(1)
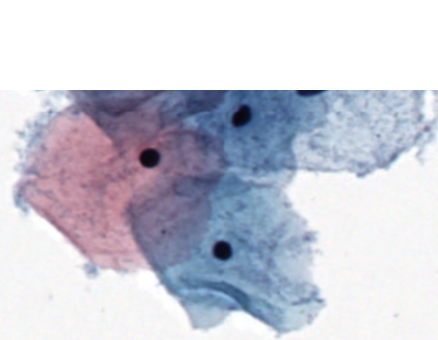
Cervical cytology, Papanicolaou stain.
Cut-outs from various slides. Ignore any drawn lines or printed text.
Read as superficial squamous cell(s).
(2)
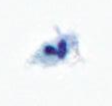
This shows polymorphonuclear neutrophil(s).
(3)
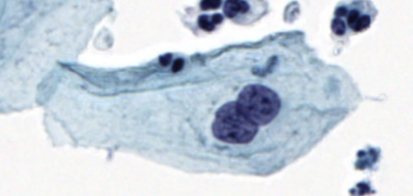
The finding here is ASC-US.
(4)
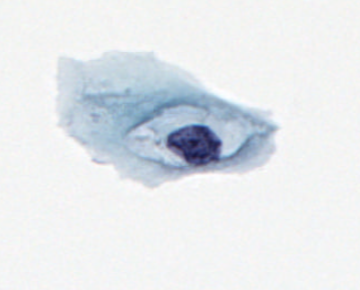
Seen here: low-grade squamous intraepithelial lesion (LSIL) (category: epithelial cell abnormality, squamous).
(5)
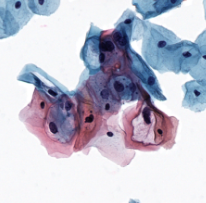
Read as low-grade squamous intraepithelial lesion (LSIL).
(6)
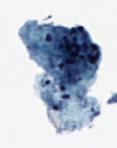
Gardnerella vaginalis (shift in flora suggestive of bacterial vaginosis). Category: organism.
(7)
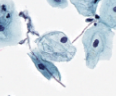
The finding here is Candida spp.
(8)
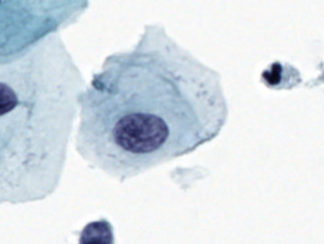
Intermediate squamous cell(s).